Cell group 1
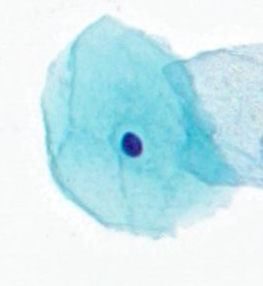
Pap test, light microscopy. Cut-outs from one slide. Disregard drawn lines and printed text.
Seen here: superficial squamous cell(s) (category: normal cellular component).
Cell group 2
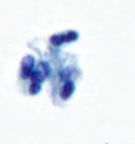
The finding here is polymorphonuclear neutrophil(s).
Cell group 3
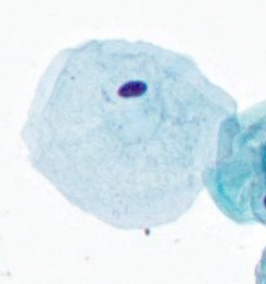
Read as superficial squamous cell(s).
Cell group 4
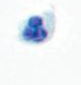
This shows polymorphonuclear neutrophil(s).